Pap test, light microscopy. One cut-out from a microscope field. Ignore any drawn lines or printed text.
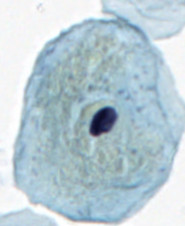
Finding: superficial squamous cell(s)
Category: normal cellular component